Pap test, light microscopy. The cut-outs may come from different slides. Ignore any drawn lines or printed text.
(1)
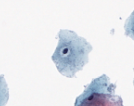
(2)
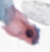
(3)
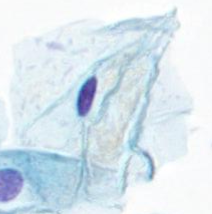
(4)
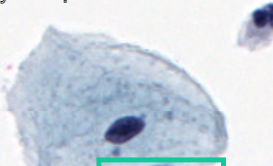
{"image_1": "squamous cell(s) with a perinuclear halo", "image_2": "keratotic change", "image_3": "LSIL", "image_4": "intermediate squamous cell(s)"}